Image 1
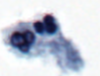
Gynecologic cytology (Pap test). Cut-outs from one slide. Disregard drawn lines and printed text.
{"finding": "neutrophil(s)"}
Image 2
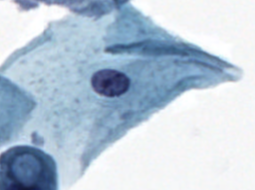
{"finding": "intermediate squamous cell(s)", "category": "normal cellular component"}